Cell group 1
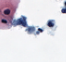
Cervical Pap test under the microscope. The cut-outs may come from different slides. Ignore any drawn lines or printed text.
The finding here is Trichomonas vaginalis.
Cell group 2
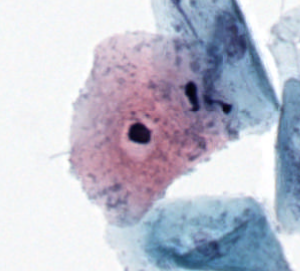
This shows squamous cell(s) with a perinuclear halo.